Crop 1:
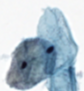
Papanicolaou-stained cervical cytology.
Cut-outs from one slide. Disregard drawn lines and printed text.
Superficial squamous cell(s). Category: normal cellular component.
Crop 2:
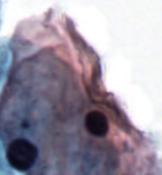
The finding here is superficial squamous cell(s).
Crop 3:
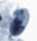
Read as endocervical cell(s).